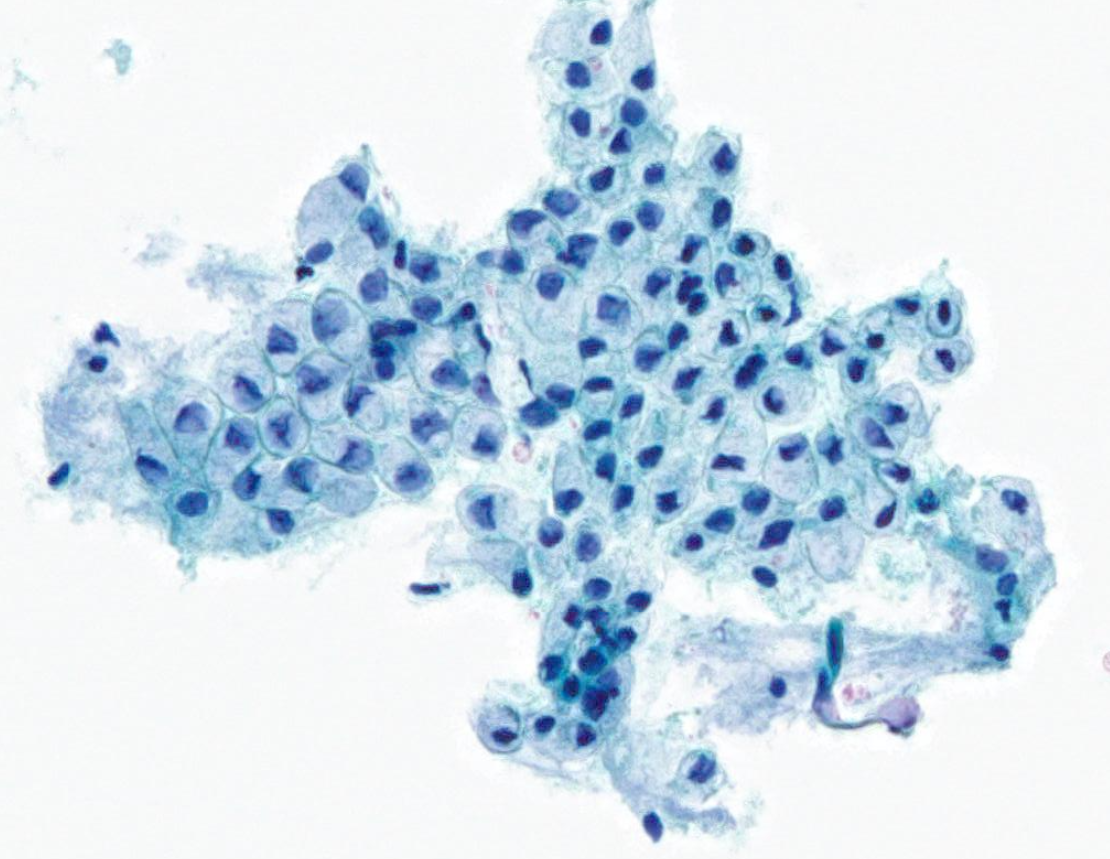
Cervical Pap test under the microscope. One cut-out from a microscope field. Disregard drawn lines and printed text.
Interpretation: endocervical glandular cell(s).